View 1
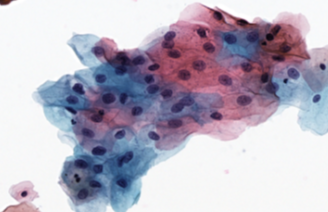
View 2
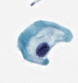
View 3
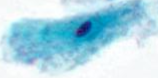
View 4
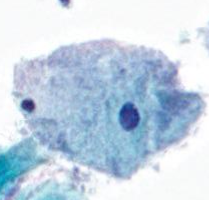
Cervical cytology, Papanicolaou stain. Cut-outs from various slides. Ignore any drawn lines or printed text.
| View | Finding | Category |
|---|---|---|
| 1 | atypical squamous cells of undetermined significance (ASC-US) | epithelial cell abnormality, squamous |
| 2 | LSIL | epithelial cell abnormality, squamous |
| 3 | superficial squamous cell(s) | normal cellular component |
| 4 | shift in flora suggestive of bacterial vaginosis | organism |